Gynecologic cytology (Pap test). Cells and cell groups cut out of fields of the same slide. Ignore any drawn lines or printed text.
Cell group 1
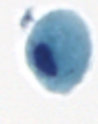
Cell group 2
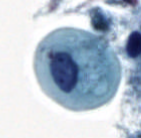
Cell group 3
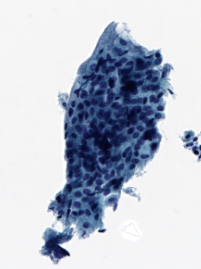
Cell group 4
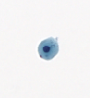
Cell group 1: parabasal cell(s)
Cell group 2: parabasal cell(s)
Cell group 3: parabasal cell(s)
Cell group 4: parabasal cell(s)